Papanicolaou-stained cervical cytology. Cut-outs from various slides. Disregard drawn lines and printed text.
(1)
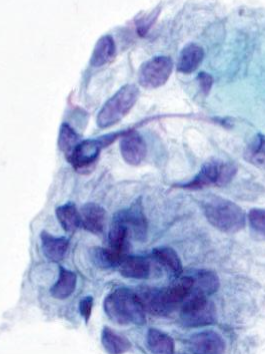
{"finding": "endocervical cell(s)", "category": "normal cellular component"}
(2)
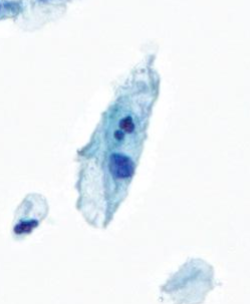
{"finding": "intermediate squamous cell(s)", "category": "normal cellular component"}